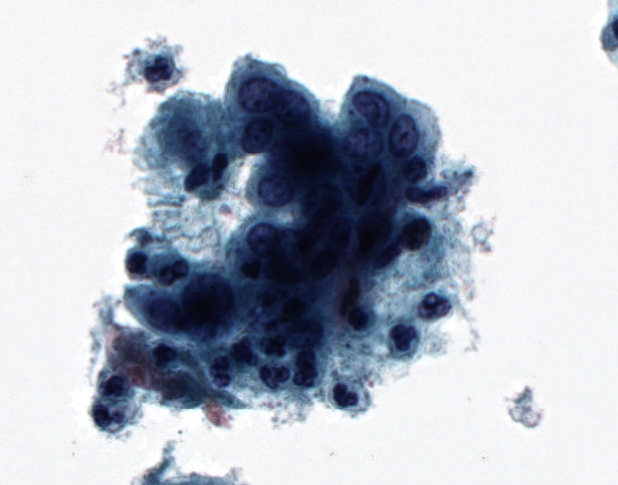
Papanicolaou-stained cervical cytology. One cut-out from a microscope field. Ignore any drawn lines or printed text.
This shows squamous cell carcinoma.